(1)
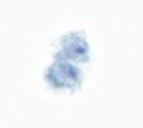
Cervical Pap test under the microscope.
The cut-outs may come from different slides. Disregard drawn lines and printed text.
Finding: Trichomonas vaginalis
Category: organism
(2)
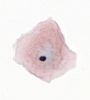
Finding: superficial squamous cell(s)
Category: normal cellular component
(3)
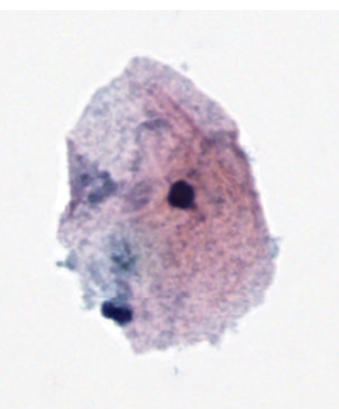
Finding: Gardnerella vaginalis (shift in flora suggestive of bacterial vaginosis)
Category: organism
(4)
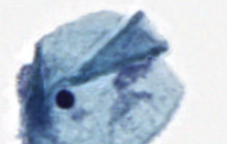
Finding: intermediate squamous cell(s)
Category: normal cellular component
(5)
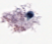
Finding: lymphocyte(s)
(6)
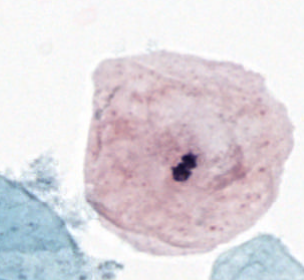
Finding: superficial squamous cell(s)
Category: normal cellular component
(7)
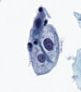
Finding: LSIL
Category: epithelial cell abnormality, squamous
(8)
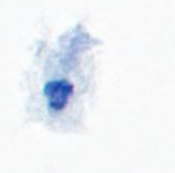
Finding: polymorphonuclear neutrophil(s)